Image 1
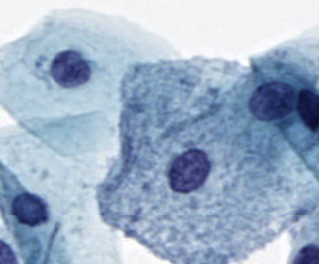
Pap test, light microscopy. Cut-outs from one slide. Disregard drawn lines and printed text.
{"finding": "Gardnerella vaginalis", "category": "organism"}
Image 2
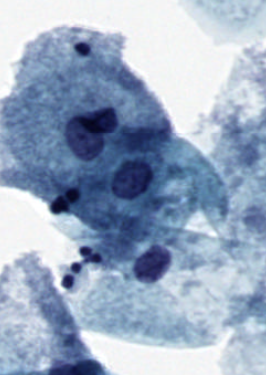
{"finding": "intermediate squamous cell(s)", "category": "normal cellular component"}
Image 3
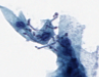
{"finding": "Candida spp.", "category": "organism"}
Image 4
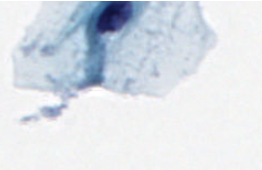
{"finding": "superficial squamous cell(s)", "category": "normal cellular component"}
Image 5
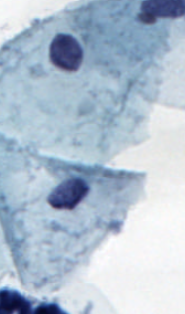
{"finding": "intermediate squamous cell(s)", "category": "normal cellular component"}